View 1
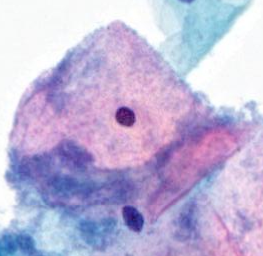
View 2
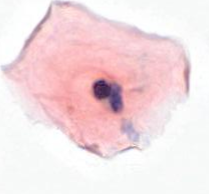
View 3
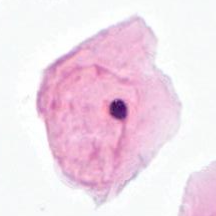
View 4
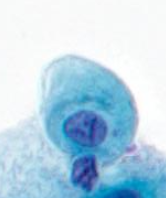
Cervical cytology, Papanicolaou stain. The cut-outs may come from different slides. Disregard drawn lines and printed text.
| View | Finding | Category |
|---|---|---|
| 1 | Gardnerella vaginalis (shift in flora suggestive of bacterial vaginosis) | organism |
| 2 | superficial squamous cell(s) | normal cellular component |
| 3 | superficial squamous cell(s) | normal cellular component |
| 4 | ASC-H | epithelial cell abnormality, squamous |